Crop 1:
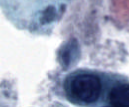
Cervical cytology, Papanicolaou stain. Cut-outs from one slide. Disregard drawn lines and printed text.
Trichomonas vaginalis.
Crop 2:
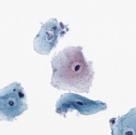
Interpretation: squamous cell(s) with a perinuclear halo.
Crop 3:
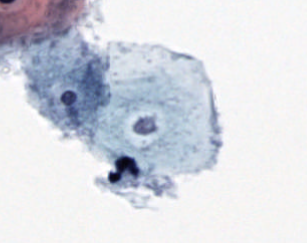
The finding here is squamous cell(s) with a perinuclear halo.